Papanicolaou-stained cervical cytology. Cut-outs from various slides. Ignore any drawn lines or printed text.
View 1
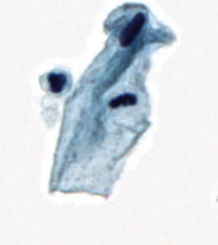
Finding: intermediate squamous cell(s)
Category: normal cellular component
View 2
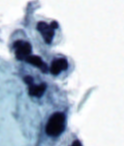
Finding: neutrophil(s)
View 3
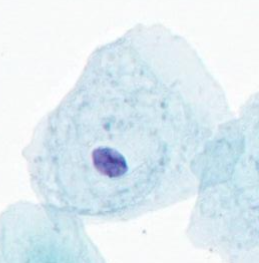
Finding: intermediate squamous cell(s)
Category: normal cellular component